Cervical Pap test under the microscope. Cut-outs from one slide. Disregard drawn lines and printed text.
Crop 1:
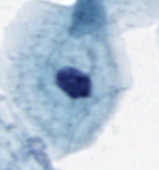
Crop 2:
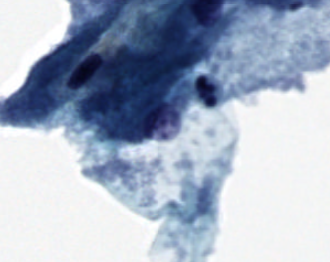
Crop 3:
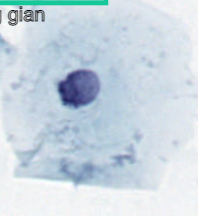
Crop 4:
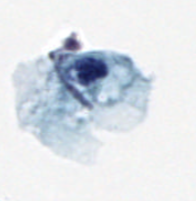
Crop 1: superficial squamous cell(s)
Crop 2: superficial squamous cell(s)
Crop 3: intermediate squamous cell(s)
Crop 4: fungal organisms morphologically consistent with Candida spp.